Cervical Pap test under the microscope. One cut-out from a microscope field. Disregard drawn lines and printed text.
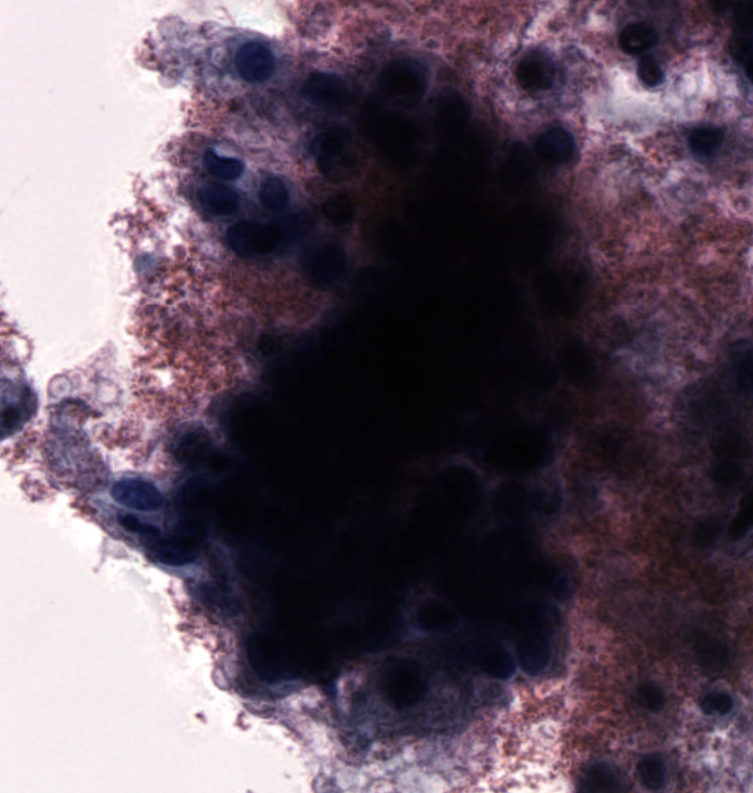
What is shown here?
Squamous cell carcinoma (SCC).